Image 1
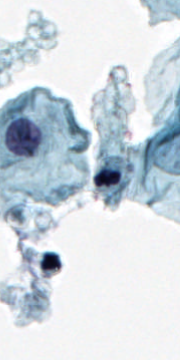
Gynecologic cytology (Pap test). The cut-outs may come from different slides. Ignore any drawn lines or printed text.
Intermediate squamous cell(s). Category: normal cellular component.
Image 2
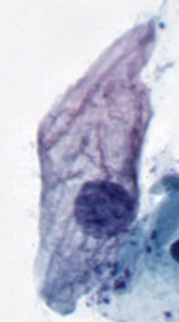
ASC-US.
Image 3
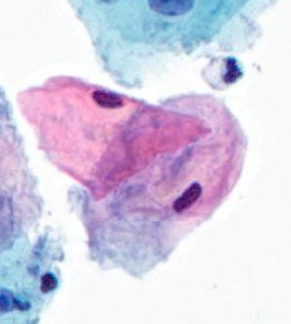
Seen here: superficial squamous cell(s) (category: normal cellular component).
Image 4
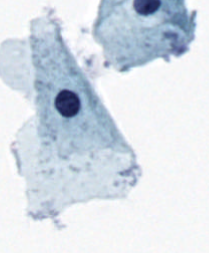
This shows intermediate squamous cell(s).
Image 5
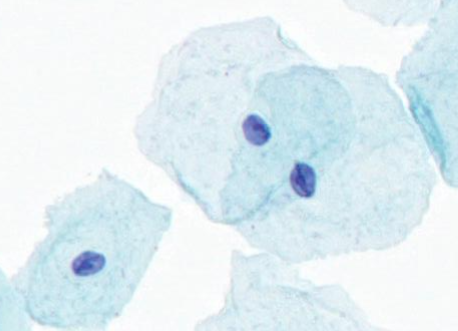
Intermediate squamous cell(s). Category: normal cellular component.
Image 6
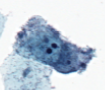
Read as Gardnerella vaginalis (shift in flora suggestive of bacterial vaginosis).
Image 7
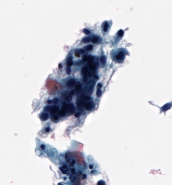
The finding here is squamous metaplasia.
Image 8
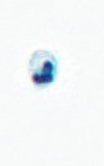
Interpretation: neutrophil(s).